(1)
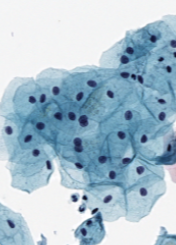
Papanicolaou-stained cervical cytology.
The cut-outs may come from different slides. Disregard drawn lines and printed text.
The finding here is intermediate squamous cell(s).
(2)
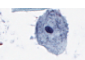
Seen here: Gardnerella vaginalis (category: organism).
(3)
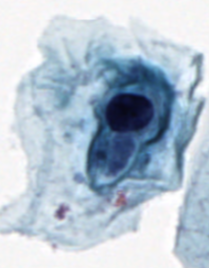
Seen here: low-grade squamous intraepithelial lesion (LSIL) (category: epithelial cell abnormality, squamous).
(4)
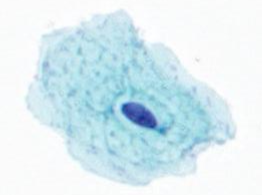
The finding here is intermediate squamous cell(s).
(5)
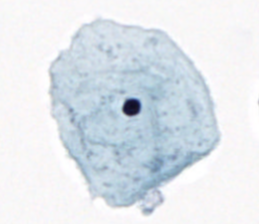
Superficial squamous cell(s). Category: normal cellular component.